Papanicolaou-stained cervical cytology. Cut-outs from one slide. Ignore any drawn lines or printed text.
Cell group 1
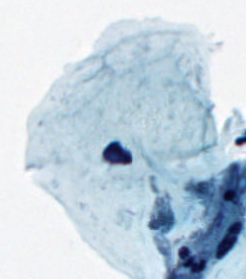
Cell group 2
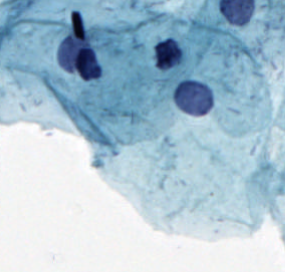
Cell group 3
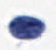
Cell group 1: superficial squamous cell(s)
Cell group 2: intermediate squamous cell(s)
Cell group 3: lymphocyte(s)